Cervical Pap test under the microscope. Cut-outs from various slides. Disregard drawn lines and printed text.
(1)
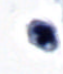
Finding: neutrophil(s)
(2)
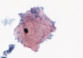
Finding: superficial squamous cell(s)
Category: normal cellular component